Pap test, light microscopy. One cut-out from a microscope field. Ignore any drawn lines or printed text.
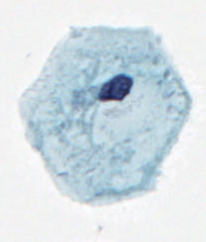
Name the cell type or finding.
Intermediate squamous cell(s). Category: normal cellular component.